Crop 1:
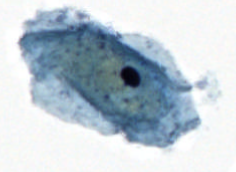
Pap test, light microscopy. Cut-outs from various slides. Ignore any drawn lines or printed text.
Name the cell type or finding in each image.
Seen here: superficial squamous cell(s) (category: normal cellular component).
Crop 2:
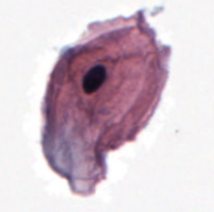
Superficial squamous cell(s).
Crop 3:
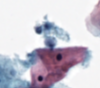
Seen here: Trichomonas vaginalis (category: organism).
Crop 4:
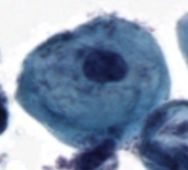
Interpretation: squamous metaplasia.